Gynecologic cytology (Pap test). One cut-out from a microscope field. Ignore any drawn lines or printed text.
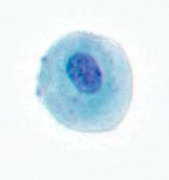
Parabasal cell(s). Category: normal cellular component.